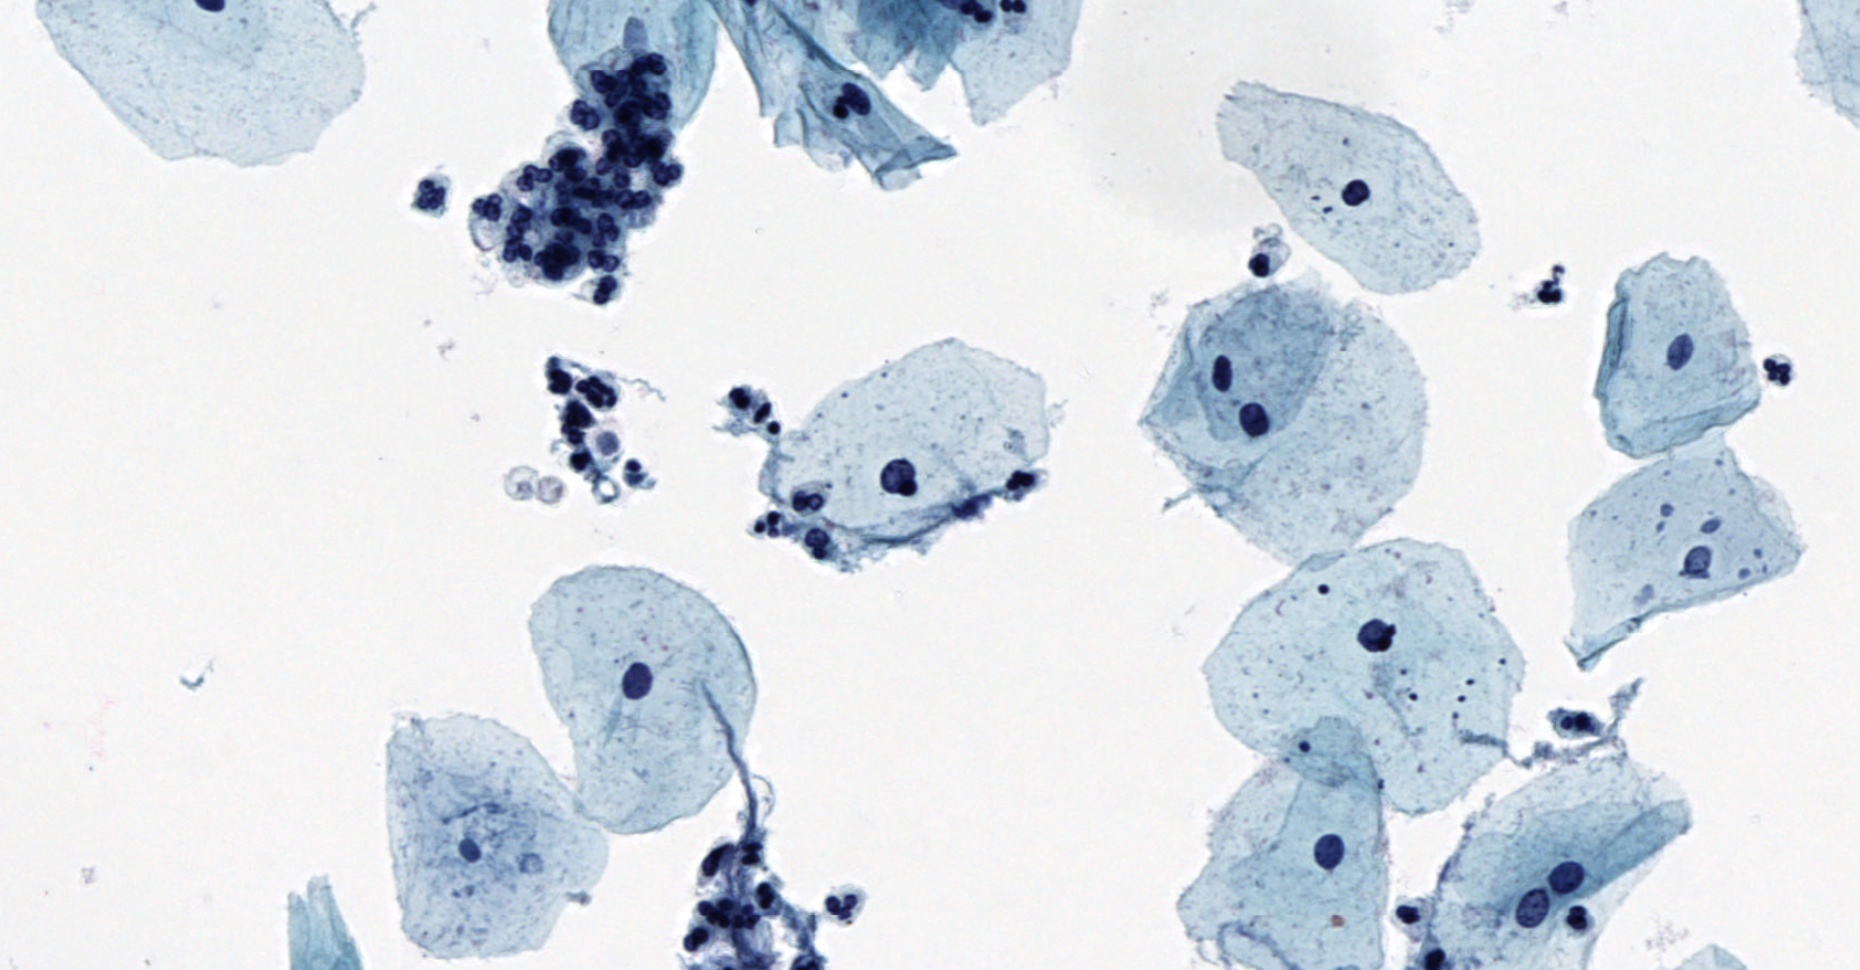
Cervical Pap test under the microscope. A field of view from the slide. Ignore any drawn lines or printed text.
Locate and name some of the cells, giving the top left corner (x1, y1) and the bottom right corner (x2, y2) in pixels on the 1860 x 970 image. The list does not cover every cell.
- x1=319, y1=694, x2=618, y2=969: intermediate squamous cell(s)
- x1=382, y1=51, x2=723, y2=515: neutrophil(s)
- x1=666, y1=812, x2=922, y2=970: neutrophil(s)
- x1=758, y1=292, x2=1075, y2=602: intermediate squamous cell(s)
- x1=1154, y1=117, x2=1860, y2=963: intermediate squamous cell(s)